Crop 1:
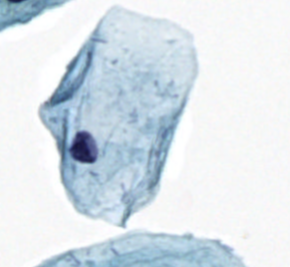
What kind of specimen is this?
Pap test, light microscopy.
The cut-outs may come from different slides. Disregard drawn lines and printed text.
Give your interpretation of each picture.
The finding here is intermediate squamous cell(s).
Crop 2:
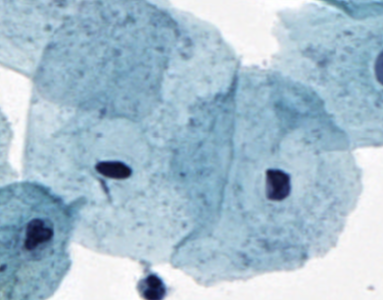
Superficial squamous cell(s).
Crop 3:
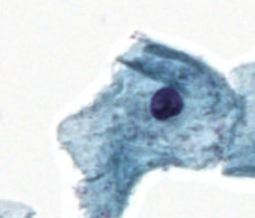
Read as intermediate squamous cell(s).
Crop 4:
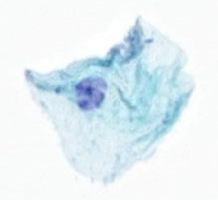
Seen here: intermediate squamous cell(s) (category: normal cellular component).
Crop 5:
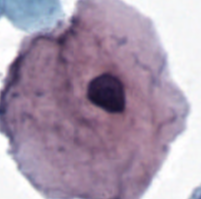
This shows superficial squamous cell(s).